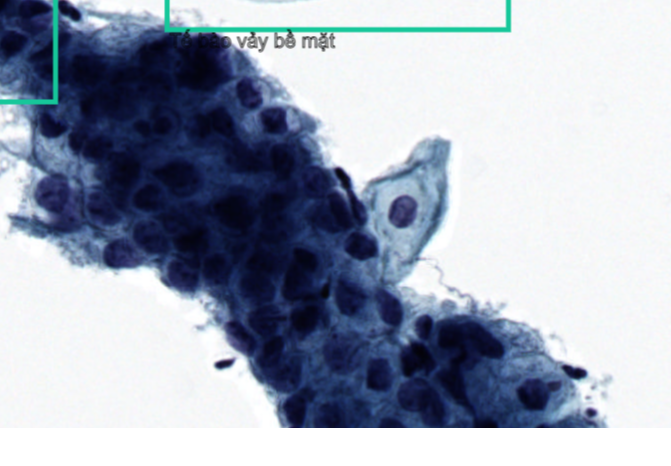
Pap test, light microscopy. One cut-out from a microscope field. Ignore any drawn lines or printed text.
This shows endocervical glandular cell(s).